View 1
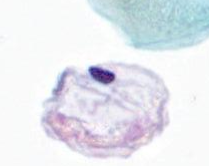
Cervical Pap test under the microscope.
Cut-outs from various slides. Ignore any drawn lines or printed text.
The finding here is superficial squamous cell(s).
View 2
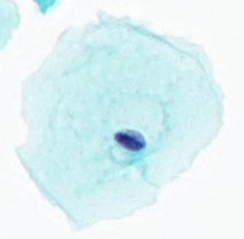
Interpretation: superficial squamous cell(s).
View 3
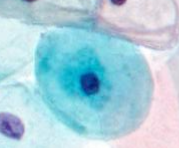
Interpretation: parabasal cell(s).